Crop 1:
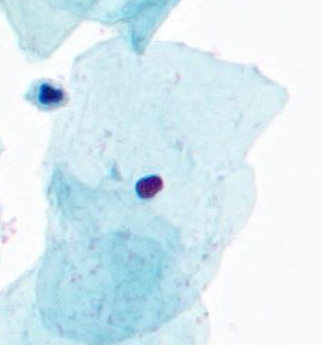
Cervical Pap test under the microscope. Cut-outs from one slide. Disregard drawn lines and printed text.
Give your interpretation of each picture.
Superficial squamous cell(s). Category: normal cellular component.
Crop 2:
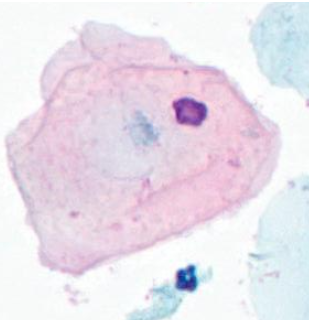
Interpretation: superficial squamous cell(s).
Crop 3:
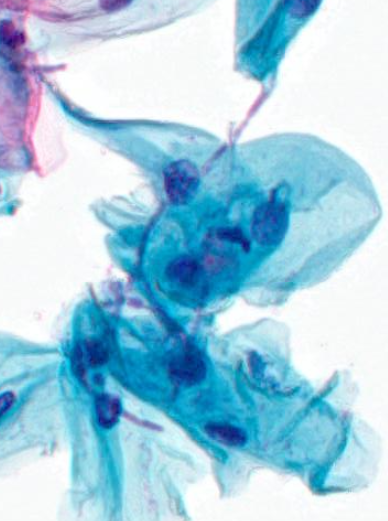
Fungal organisms morphologically consistent with Candida spp.
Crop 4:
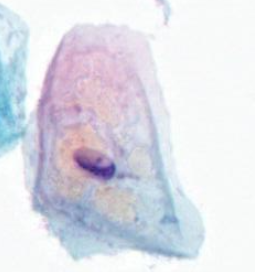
This shows superficial squamous cell(s).
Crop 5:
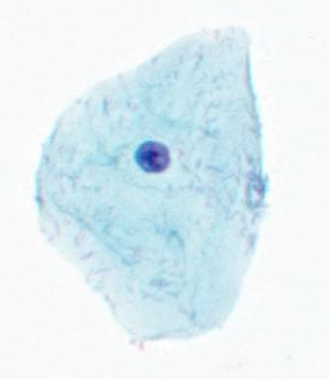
This shows superficial squamous cell(s).
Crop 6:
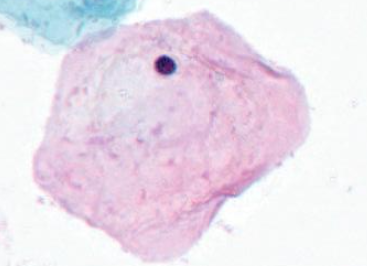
This shows superficial squamous cell(s).